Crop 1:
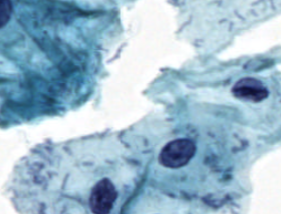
Pap test, light microscopy.
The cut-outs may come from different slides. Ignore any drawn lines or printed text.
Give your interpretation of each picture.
This shows intermediate squamous cell(s).
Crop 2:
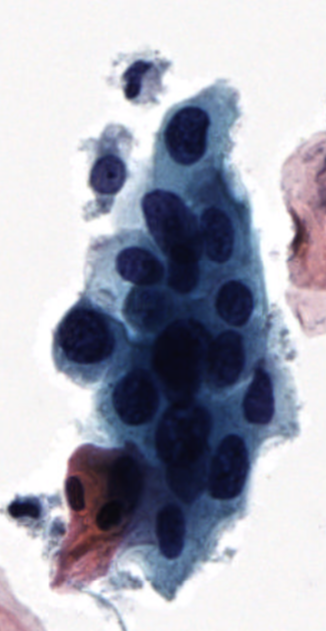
Interpretation: ASC-H.
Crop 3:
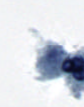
Trichomonas vaginalis. Category: organism.